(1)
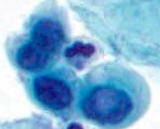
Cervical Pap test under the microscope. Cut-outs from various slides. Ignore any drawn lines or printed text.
Interpretation: ASC-H.
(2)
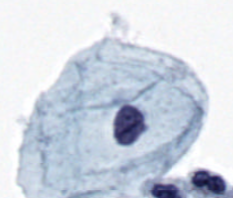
The finding here is intermediate squamous cell(s).
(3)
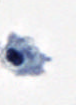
Neutrophil(s).
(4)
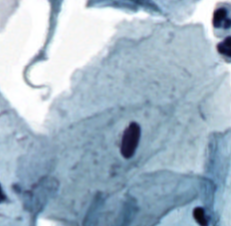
The finding here is intermediate squamous cell(s).
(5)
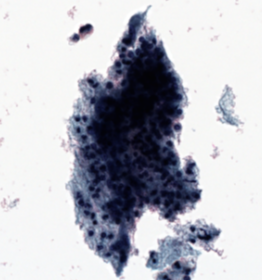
Neutrophil(s).
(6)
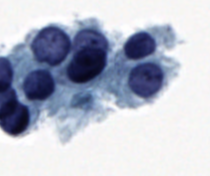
The finding here is ASC-H.
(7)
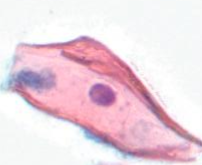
Superficial squamous cell(s). Category: normal cellular component.
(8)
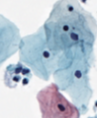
Read as intermediate squamous cell(s).